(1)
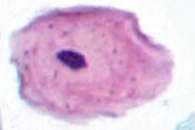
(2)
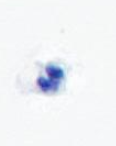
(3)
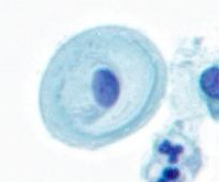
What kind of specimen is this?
Papanicolaou-stained cervical cytology.
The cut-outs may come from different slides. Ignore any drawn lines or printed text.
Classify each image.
Image 1: superficial squamous cell(s)
Image 2: neutrophil(s)
Image 3: intermediate squamous cell(s)